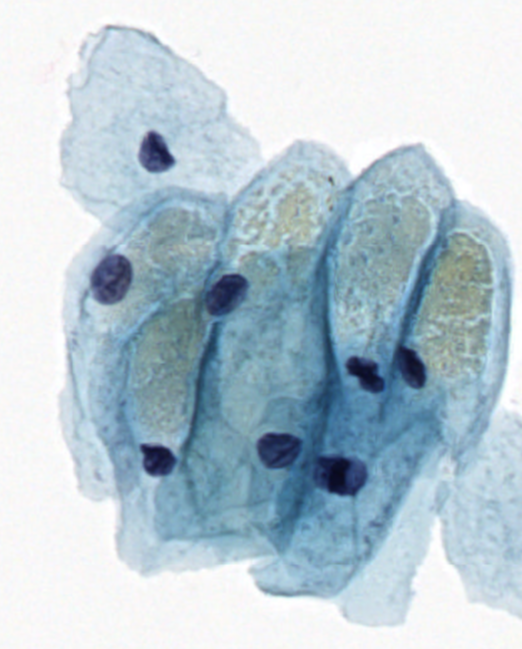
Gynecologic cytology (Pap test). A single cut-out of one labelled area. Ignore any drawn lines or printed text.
The finding here is intermediate squamous cell(s).